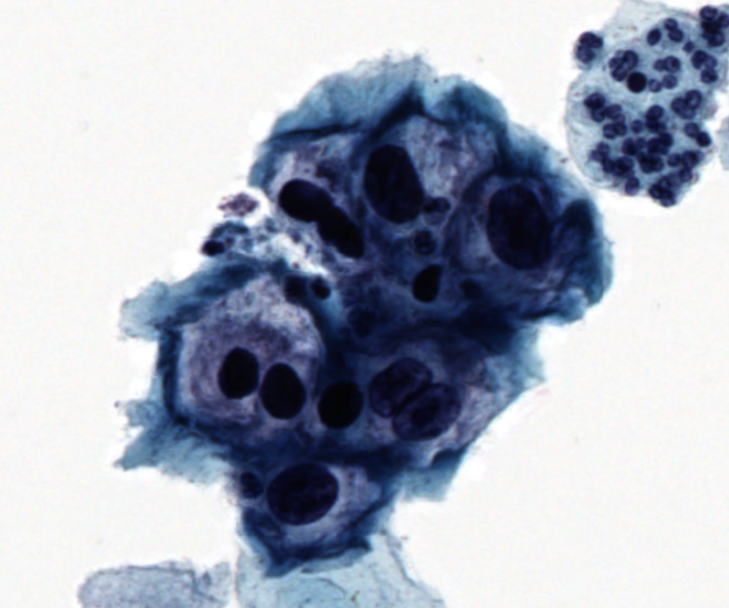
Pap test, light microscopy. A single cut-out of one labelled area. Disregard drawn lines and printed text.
Finding: low-grade squamous intraepithelial lesion (LSIL)
Category: epithelial cell abnormality, squamous